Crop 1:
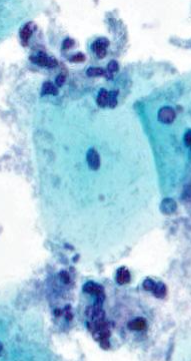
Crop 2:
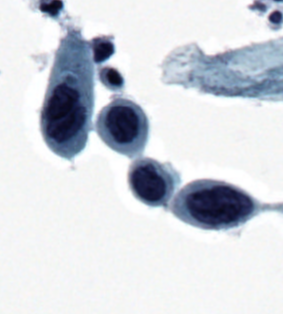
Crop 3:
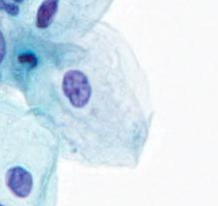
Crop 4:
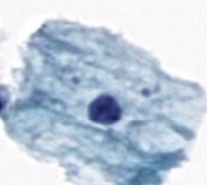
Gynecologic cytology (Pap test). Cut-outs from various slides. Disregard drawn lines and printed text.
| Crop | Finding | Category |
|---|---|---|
| 1 | neutrophil(s) | - |
| 2 | HSIL | epithelial cell abnormality, squamous |
| 3 | intermediate squamous cell(s) | normal cellular component |
| 4 | intermediate squamous cell(s) | normal cellular component |